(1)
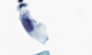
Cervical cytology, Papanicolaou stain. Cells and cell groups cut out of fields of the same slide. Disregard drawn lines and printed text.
{"finding": "ASC-H", "category": "epithelial cell abnormality, squamous"}
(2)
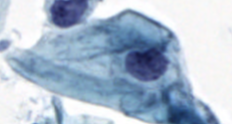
{"finding": "LSIL", "category": "epithelial cell abnormality, squamous"}
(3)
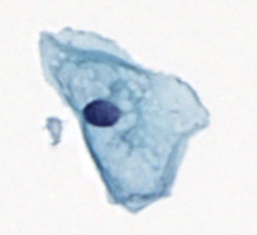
{"finding": "intermediate squamous cell(s)", "category": "normal cellular component"}
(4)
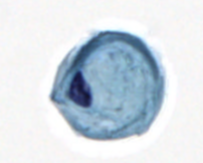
{"finding": "intermediate squamous cell(s)", "category": "normal cellular component"}
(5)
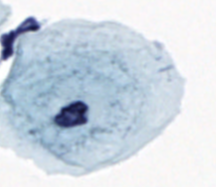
{"finding": "intermediate squamous cell(s)", "category": "normal cellular component"}